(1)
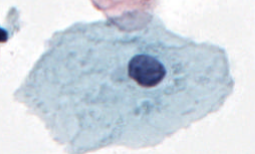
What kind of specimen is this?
Cervical cytology, Papanicolaou stain.
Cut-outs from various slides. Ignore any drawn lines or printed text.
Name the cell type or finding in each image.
Read as intermediate squamous cell(s).
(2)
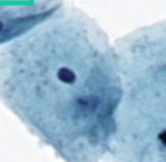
The finding here is intermediate squamous cell(s).